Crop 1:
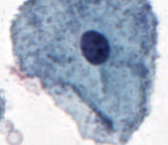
Papanicolaou-stained cervical cytology.
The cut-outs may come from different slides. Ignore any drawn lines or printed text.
This shows intermediate squamous cell(s).
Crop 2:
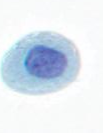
This shows ASC-H.
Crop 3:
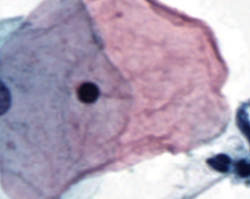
This shows superficial squamous cell(s).
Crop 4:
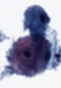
Shift in flora suggestive of bacterial vaginosis.
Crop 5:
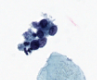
Interpretation: HSIL.